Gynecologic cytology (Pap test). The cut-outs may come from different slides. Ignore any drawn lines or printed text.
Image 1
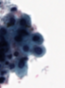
{"finding": "parabasal cell(s)", "category": "normal cellular component"}
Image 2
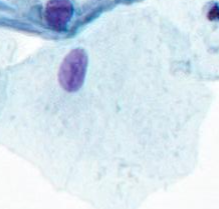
{"finding": "intermediate squamous cell(s)", "category": "normal cellular component"}
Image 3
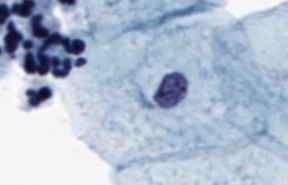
{"finding": "intermediate squamous cell(s)", "category": "normal cellular component"}
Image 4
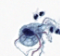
{"finding": "LSIL", "category": "epithelial cell abnormality, squamous"}
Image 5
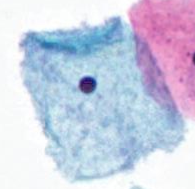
{"finding": "Gardnerella vaginalis", "category": "organism"}